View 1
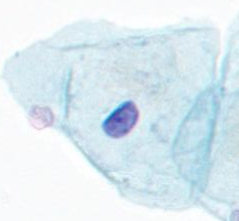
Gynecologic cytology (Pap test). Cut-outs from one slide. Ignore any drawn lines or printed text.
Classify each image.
Read as intermediate squamous cell(s).
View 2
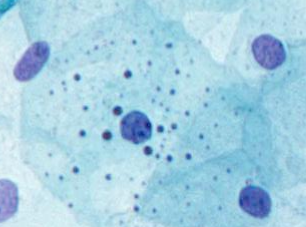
Read as intermediate squamous cell(s).
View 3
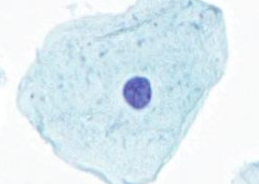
Intermediate squamous cell(s). Category: normal cellular component.
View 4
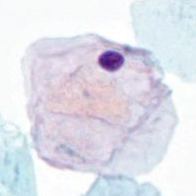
The finding here is superficial squamous cell(s).
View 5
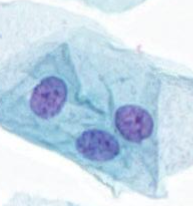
Intermediate squamous cell(s). Category: normal cellular component.
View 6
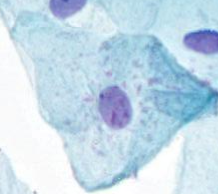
This shows intermediate squamous cell(s).
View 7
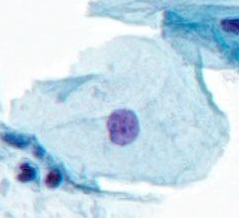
Seen here: intermediate squamous cell(s) (category: normal cellular component).
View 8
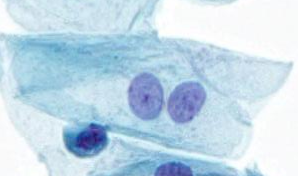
The finding here is intermediate squamous cell(s).